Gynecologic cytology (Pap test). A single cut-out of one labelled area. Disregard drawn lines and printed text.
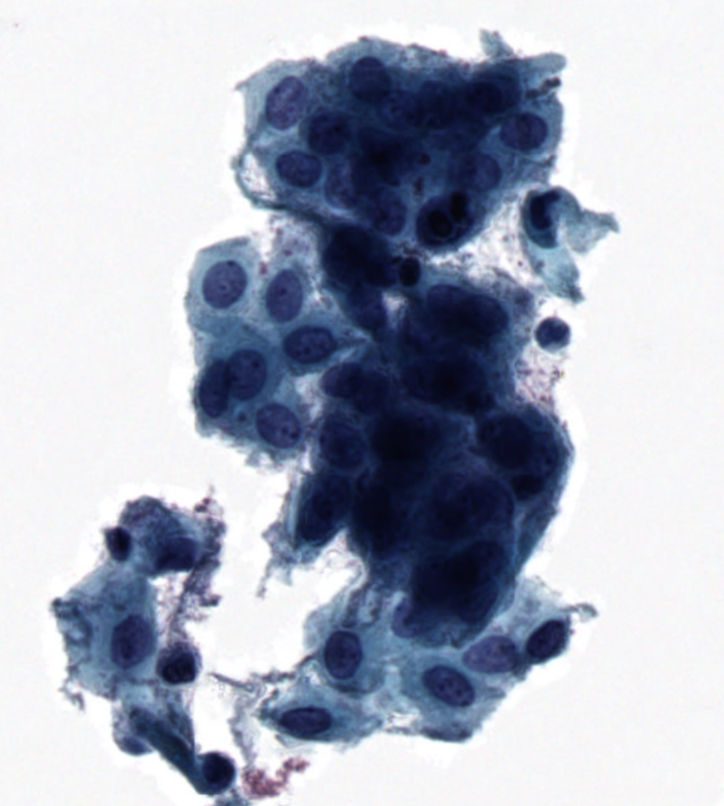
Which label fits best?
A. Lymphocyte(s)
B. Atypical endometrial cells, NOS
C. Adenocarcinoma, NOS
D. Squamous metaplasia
D. Squamous metaplasia